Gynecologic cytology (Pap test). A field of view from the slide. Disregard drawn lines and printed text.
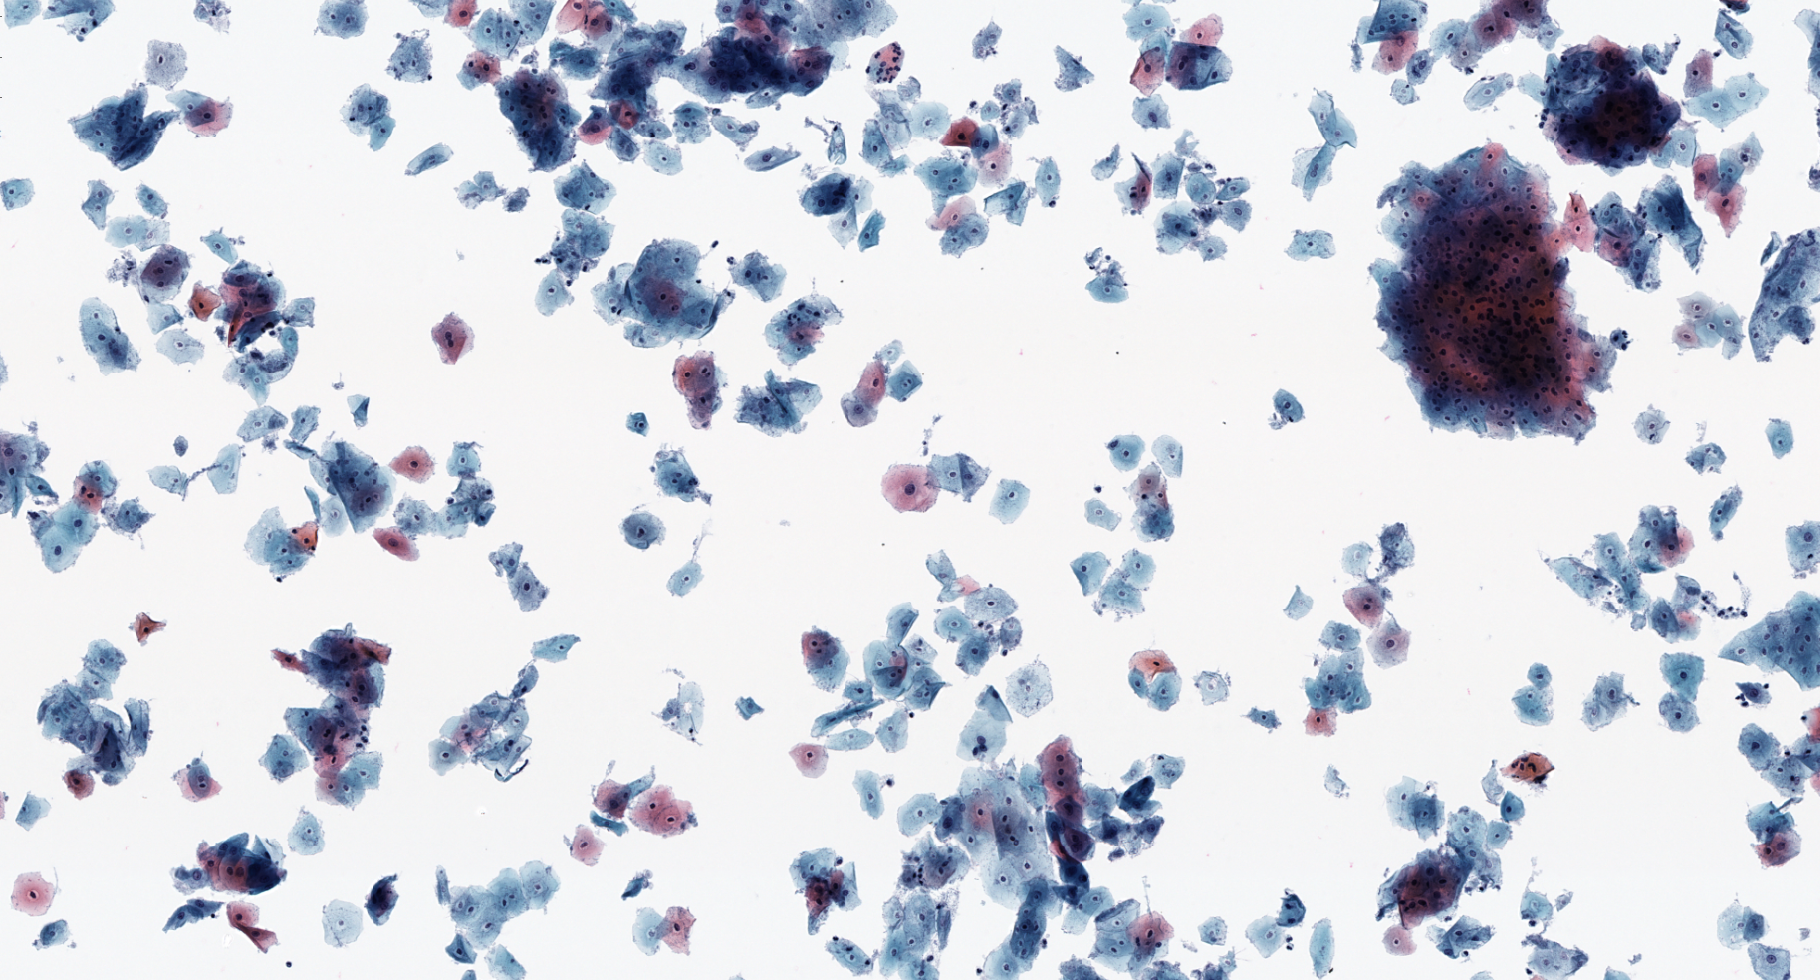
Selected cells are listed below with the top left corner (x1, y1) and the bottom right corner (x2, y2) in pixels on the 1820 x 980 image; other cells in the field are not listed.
Squamous cell(s) with a perinuclear halo at x1=422, y1=849, x2=575, y2=980
Squamous cell(s) with a perinuclear halo at x1=633, y1=539, x2=740, y2=625